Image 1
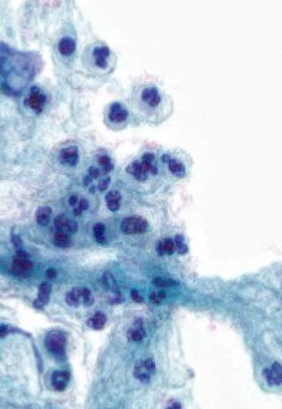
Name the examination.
Gynecologic cytology (Pap test).
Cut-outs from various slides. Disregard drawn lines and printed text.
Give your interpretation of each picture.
Interpretation: polymorphonuclear neutrophil(s).
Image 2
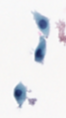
Interpretation: squamous metaplasia.
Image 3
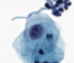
LSIL. Category: epithelial cell abnormality, squamous.
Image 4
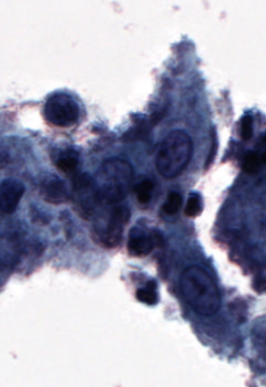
Seen here: squamous metaplasia (category: non-neoplastic finding).
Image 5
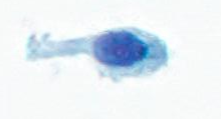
This shows squamous metaplasia.